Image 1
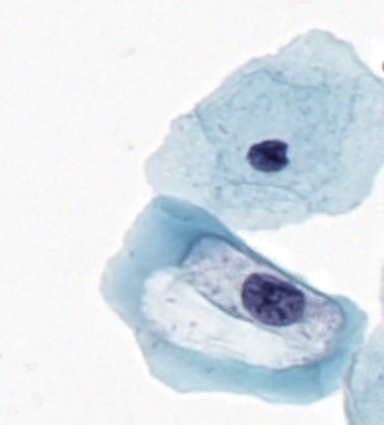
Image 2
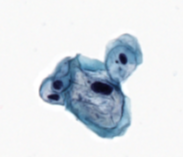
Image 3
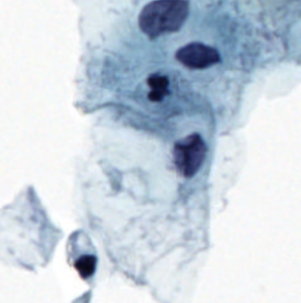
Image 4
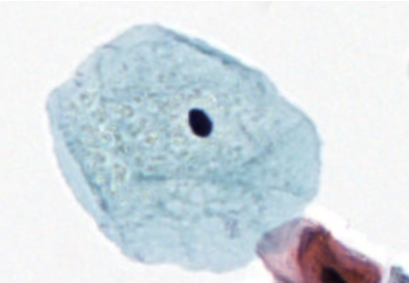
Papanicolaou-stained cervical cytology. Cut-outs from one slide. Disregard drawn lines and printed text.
Image 1: low-grade squamous intraepithelial lesion (LSIL)
Image 2: low-grade squamous intraepithelial lesion (LSIL)
Image 3: intermediate squamous cell(s)
Image 4: superficial squamous cell(s)